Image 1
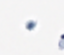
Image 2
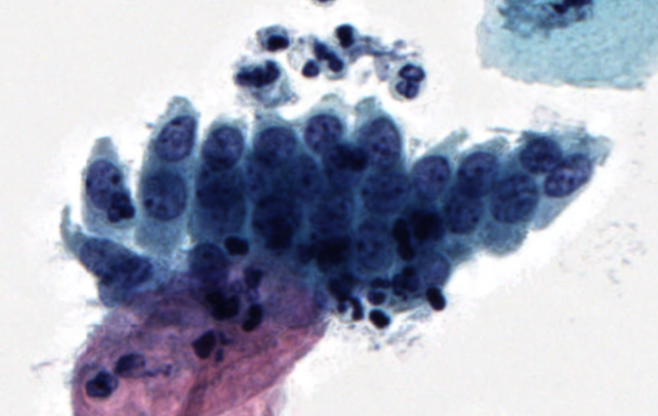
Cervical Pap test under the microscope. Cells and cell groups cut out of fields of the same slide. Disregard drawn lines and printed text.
Image 1: Trichomonas vaginalis
Image 2: endocervical cell(s)